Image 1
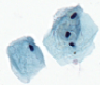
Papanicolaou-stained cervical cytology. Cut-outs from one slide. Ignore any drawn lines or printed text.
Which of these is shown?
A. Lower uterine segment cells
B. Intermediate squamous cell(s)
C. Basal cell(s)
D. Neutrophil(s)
B. Intermediate squamous cell(s)
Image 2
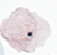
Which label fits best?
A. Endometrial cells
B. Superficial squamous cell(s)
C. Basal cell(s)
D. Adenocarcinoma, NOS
B. Superficial squamous cell(s)
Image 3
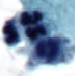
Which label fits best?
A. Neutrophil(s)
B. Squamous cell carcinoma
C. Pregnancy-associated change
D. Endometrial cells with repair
A. Neutrophil(s)